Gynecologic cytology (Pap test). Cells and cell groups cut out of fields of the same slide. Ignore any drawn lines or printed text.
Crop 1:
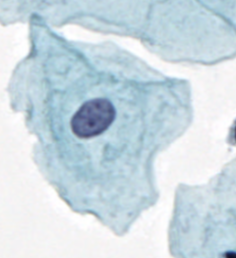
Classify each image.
Seen here: intermediate squamous cell(s) (category: normal cellular component).
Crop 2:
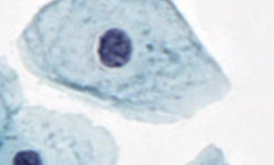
Read as intermediate squamous cell(s).
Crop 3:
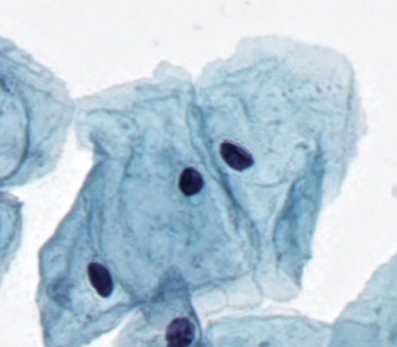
The finding here is superficial squamous cell(s).